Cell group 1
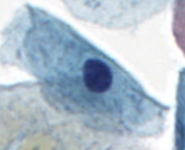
Papanicolaou-stained cervical cytology.
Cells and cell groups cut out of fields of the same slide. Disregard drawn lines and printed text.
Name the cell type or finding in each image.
Seen here: intermediate squamous cell(s) (category: normal cellular component).
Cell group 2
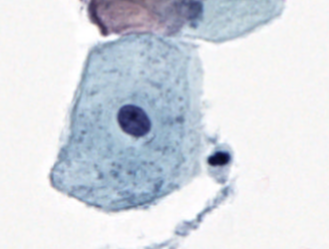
The finding here is intermediate squamous cell(s).
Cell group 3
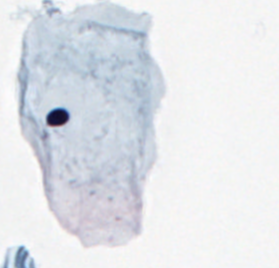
The finding here is superficial squamous cell(s).
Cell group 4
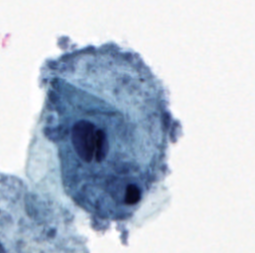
This shows intermediate squamous cell(s).